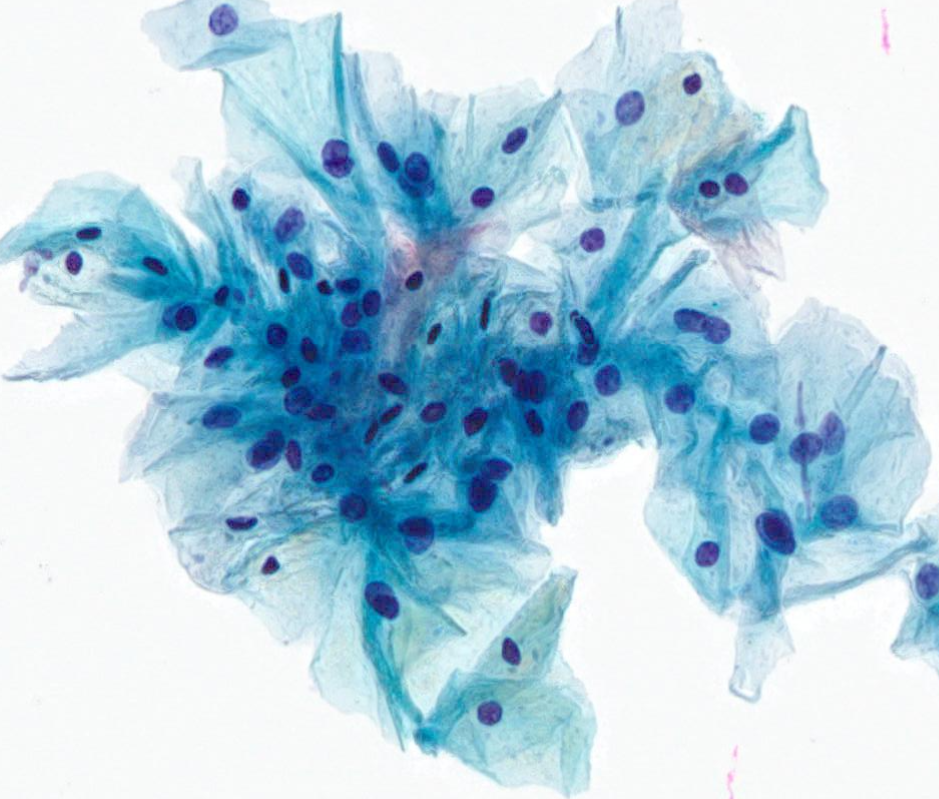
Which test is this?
Cervical Pap test under the microscope.
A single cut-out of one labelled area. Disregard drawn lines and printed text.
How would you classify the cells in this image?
Interpretation: fungal organisms morphologically consistent with Candida spp.